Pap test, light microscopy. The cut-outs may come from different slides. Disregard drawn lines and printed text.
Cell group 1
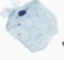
The finding here is superficial squamous cell(s).
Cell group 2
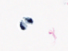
Interpretation: polymorphonuclear neutrophil(s).
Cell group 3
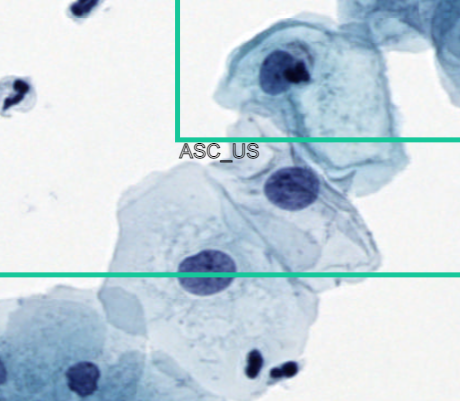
This shows atypical squamous cells of undetermined significance (ASC-US).